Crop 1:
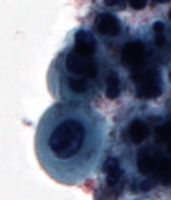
Cervical cytology, Papanicolaou stain.
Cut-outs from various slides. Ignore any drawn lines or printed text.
Finding: parabasal cell(s)
Category: normal cellular component
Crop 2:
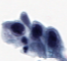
Finding: high-grade squamous intraepithelial lesion (HSIL)
Category: epithelial cell abnormality, squamous
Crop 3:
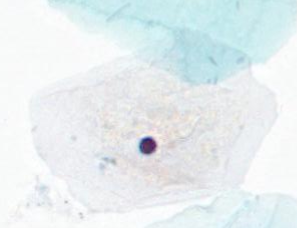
Finding: superficial squamous cell(s)
Category: normal cellular component